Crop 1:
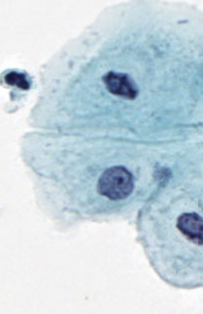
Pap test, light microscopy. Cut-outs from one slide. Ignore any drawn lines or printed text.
The finding here is intermediate squamous cell(s).
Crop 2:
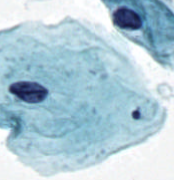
Interpretation: intermediate squamous cell(s).
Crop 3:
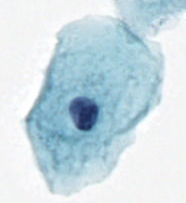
Read as intermediate squamous cell(s).
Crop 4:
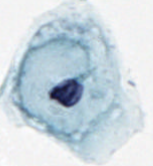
The finding here is intermediate squamous cell(s).